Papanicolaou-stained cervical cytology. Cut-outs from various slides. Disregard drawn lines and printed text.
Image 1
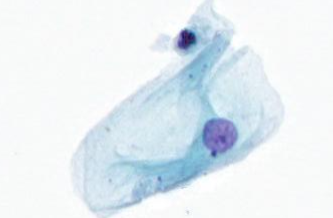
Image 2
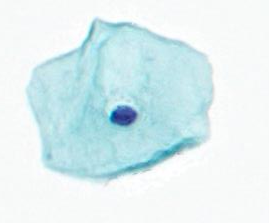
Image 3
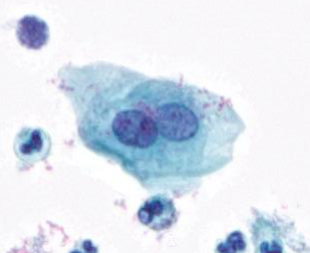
Image 1: intermediate squamous cell(s)
Image 2: intermediate squamous cell(s)
Image 3: ASC-US